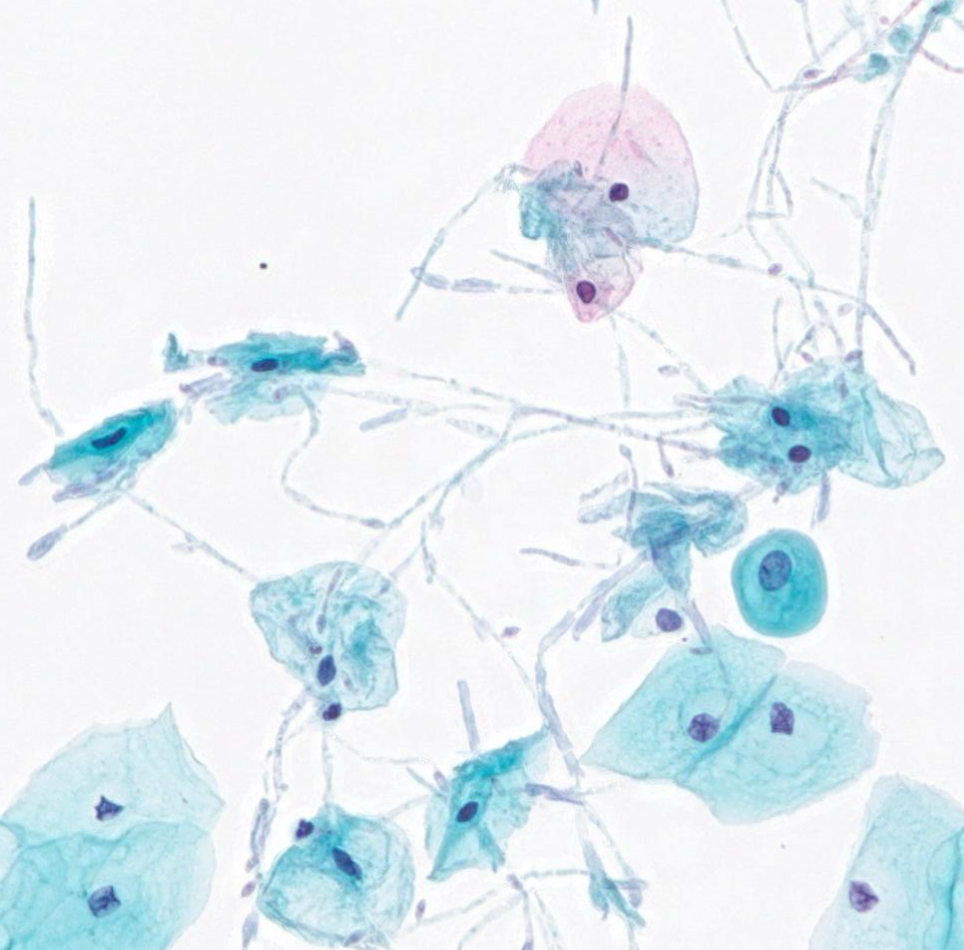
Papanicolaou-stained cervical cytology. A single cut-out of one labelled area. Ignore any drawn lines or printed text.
The finding here is fungal organisms morphologically consistent with Candida spp.